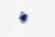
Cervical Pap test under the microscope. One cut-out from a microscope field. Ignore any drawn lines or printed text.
Finding: neutrophil(s)